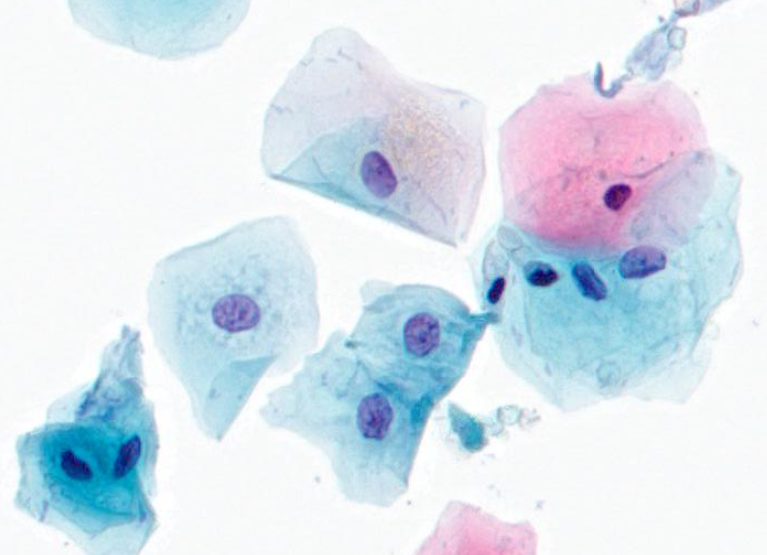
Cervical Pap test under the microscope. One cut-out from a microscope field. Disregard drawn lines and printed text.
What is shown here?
Intermediate squamous cell(s). Category: normal cellular component.